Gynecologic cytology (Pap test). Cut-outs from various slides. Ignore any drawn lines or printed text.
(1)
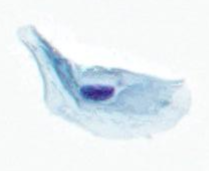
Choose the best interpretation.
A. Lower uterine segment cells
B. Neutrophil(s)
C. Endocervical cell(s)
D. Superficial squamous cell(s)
D. Superficial squamous cell(s)
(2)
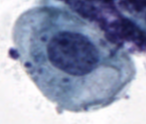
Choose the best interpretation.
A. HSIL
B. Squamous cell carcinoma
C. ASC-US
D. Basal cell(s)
C. ASC-US
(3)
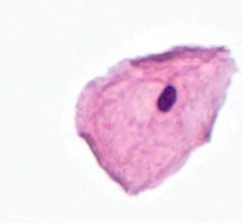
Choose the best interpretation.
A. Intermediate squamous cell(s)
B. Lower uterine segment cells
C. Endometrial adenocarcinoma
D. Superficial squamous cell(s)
D. Superficial squamous cell(s)